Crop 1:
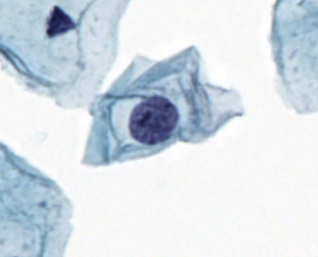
Cervical Pap test under the microscope.
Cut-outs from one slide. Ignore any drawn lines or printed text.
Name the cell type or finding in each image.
The finding here is ASC-US.
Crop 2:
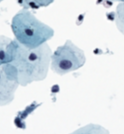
Seen here: intermediate squamous cell(s) (category: normal cellular component).